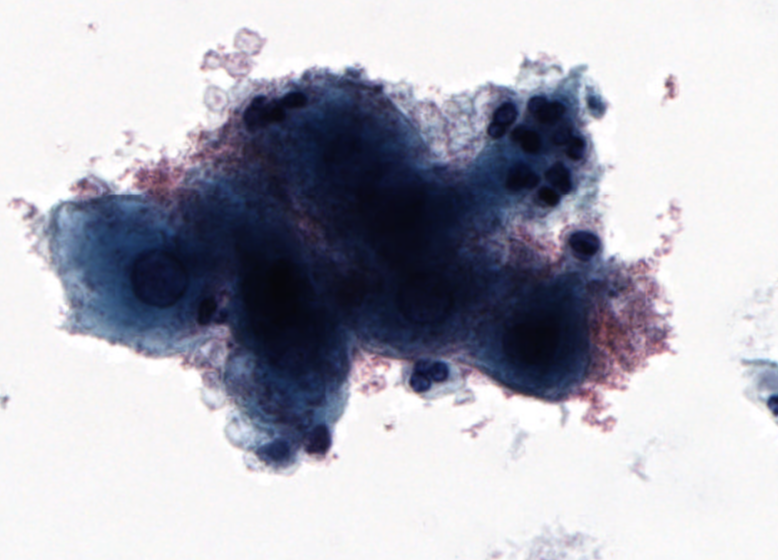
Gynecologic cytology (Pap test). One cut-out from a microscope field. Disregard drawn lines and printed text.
This shows cell(s) infected with herpes simplex virus (HSV).